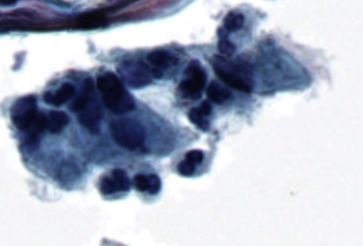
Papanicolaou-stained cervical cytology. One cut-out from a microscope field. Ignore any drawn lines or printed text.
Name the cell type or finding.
Endocervical cell(s).